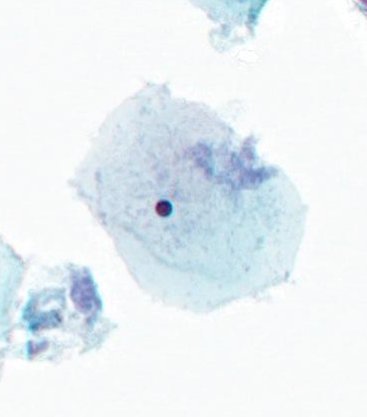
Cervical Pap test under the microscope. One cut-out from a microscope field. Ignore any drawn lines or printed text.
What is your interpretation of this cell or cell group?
The finding here is superficial squamous cell(s).